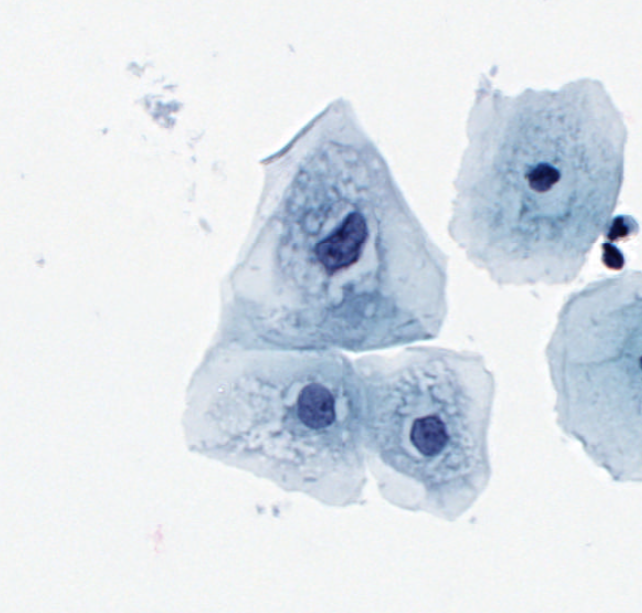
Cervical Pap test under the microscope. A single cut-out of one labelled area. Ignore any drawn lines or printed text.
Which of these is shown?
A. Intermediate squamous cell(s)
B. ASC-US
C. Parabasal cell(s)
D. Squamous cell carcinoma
A. Intermediate squamous cell(s)